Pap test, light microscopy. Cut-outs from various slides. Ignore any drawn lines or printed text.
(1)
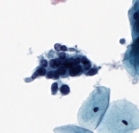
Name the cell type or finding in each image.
Endocervical glandular cell(s). Category: normal cellular component.
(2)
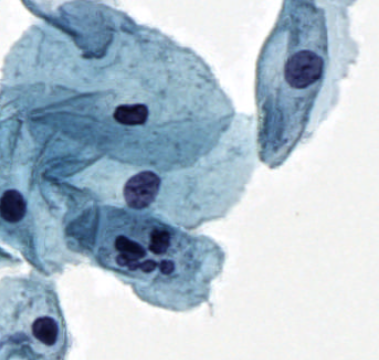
Read as intermediate squamous cell(s).
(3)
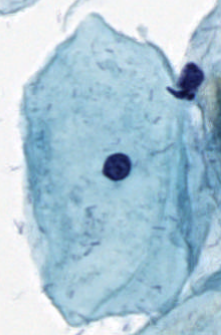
Superficial squamous cell(s). Category: normal cellular component.
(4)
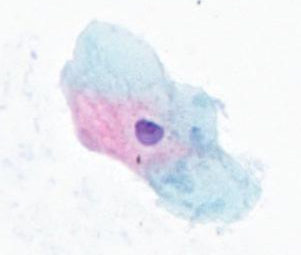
Squamous cell(s) with a perinuclear halo.
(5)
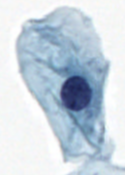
Seen here: intermediate squamous cell(s) (category: normal cellular component).
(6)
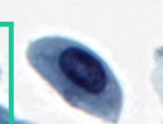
ASC-H.
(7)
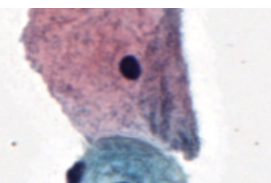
Interpretation: superficial squamous cell(s).
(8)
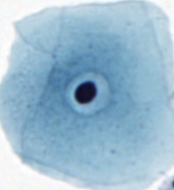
Squamous cell(s) with repair. Category: non-neoplastic finding.